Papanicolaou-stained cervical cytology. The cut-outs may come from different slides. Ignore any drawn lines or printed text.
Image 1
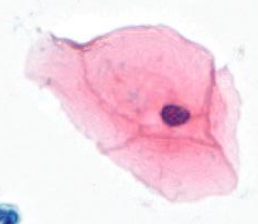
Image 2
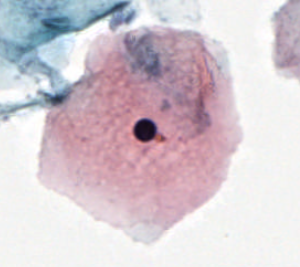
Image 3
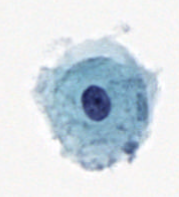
Image 1: superficial squamous cell(s)
Image 2: superficial squamous cell(s)
Image 3: intermediate squamous cell(s)